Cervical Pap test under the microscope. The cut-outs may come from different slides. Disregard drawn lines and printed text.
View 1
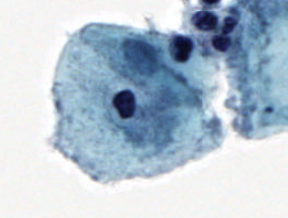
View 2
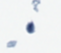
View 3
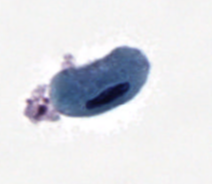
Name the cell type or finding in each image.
View 1: intermediate squamous cell(s)
View 2: Trichomonas vaginalis
View 3: squamous metaplasia